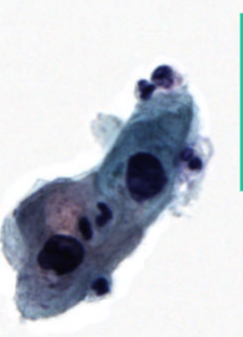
Gynecologic cytology (Pap test).
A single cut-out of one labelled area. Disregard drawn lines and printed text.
{"finding": "LSIL", "category": "epithelial cell abnormality, squamous"}